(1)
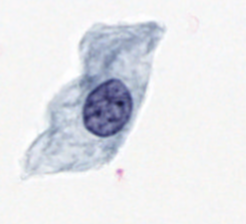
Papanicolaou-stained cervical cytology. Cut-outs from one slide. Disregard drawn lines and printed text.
Finding: atypical squamous cells of undetermined significance (ASC-US)
Category: epithelial cell abnormality, squamous
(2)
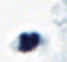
Finding: neutrophil(s)
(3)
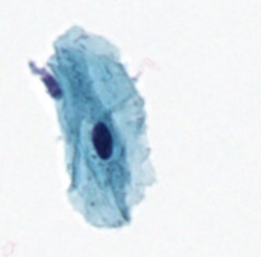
Finding: intermediate squamous cell(s)
Category: normal cellular component
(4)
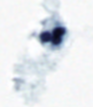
Finding: neutrophil(s)
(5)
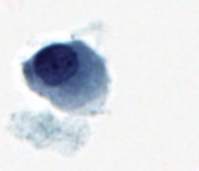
Finding: squamous metaplasia
Category: non-neoplastic finding